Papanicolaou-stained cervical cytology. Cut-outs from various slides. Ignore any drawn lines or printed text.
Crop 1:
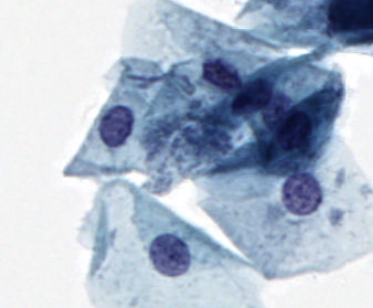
Seen here: intermediate squamous cell(s) (category: normal cellular component).
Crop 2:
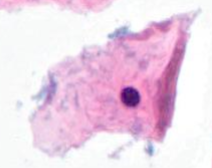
Superficial squamous cell(s). Category: normal cellular component.
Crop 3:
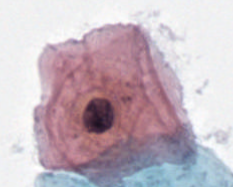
Read as superficial squamous cell(s).
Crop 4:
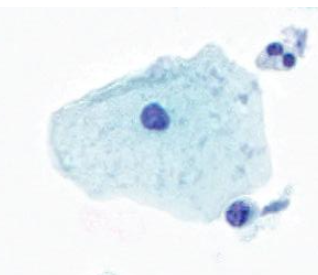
Seen here: intermediate squamous cell(s) (category: normal cellular component).
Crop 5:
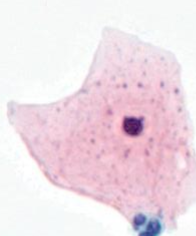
This shows superficial squamous cell(s).